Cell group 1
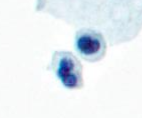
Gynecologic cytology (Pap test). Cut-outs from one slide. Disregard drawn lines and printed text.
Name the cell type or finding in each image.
Polymorphonuclear neutrophil(s).
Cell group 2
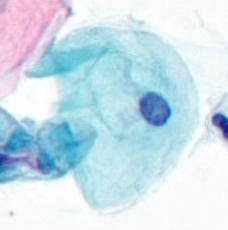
Intermediate squamous cell(s). Category: normal cellular component.
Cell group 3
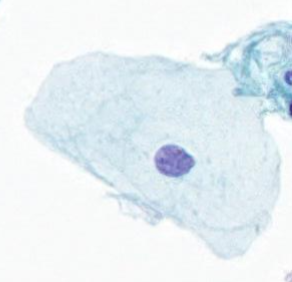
The finding here is intermediate squamous cell(s).